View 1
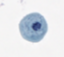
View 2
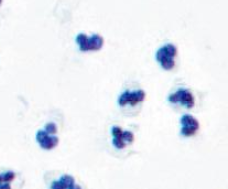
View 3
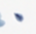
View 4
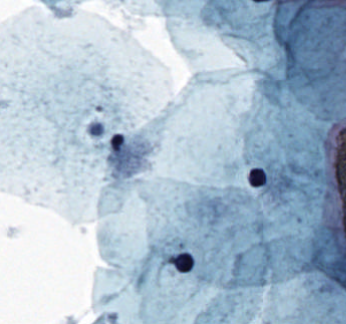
Cervical Pap test under the microscope.
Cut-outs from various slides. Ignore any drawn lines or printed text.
{"view_1": "squamous metaplasia", "view_2": "neutrophil(s)", "view_3": "Trichomonas vaginalis", "view_4": "superficial squamous cell(s)"}